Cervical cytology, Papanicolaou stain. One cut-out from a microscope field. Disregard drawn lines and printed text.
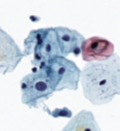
{"finding": "ASC-US", "category": "epithelial cell abnormality, squamous"}